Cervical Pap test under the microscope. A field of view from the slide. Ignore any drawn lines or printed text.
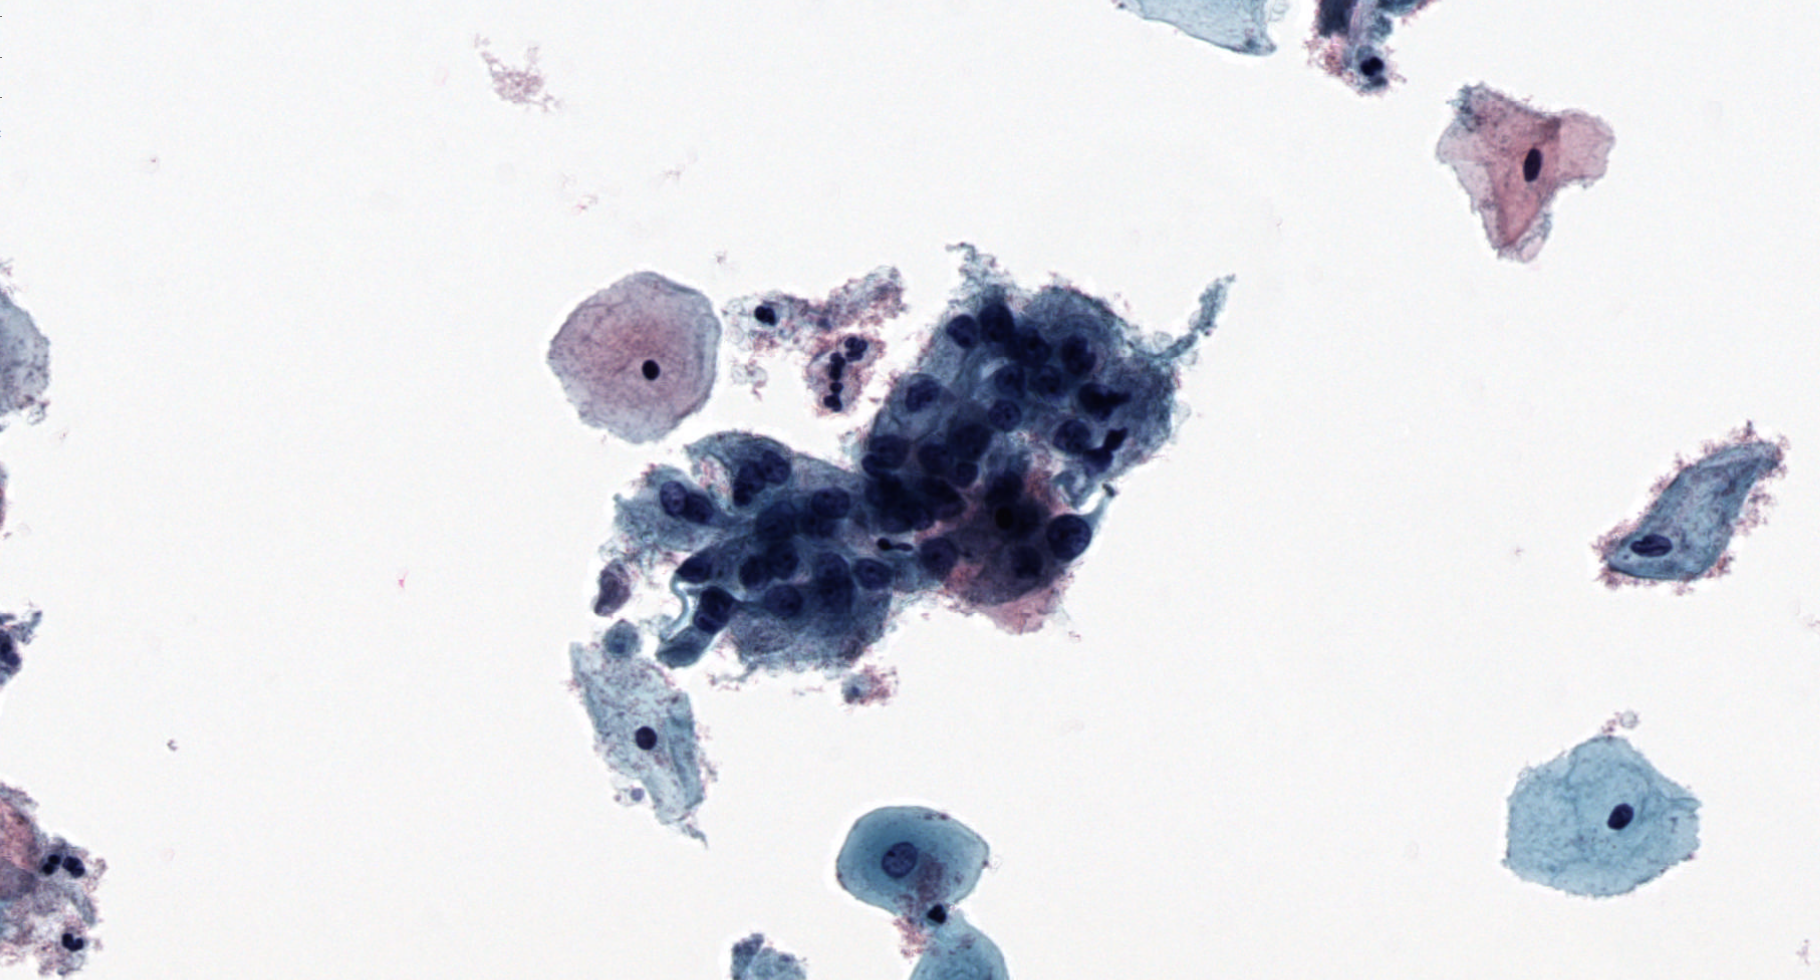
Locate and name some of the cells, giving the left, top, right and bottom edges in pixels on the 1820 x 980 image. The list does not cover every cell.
Endocervical glandular cell(s) at left=576, top=192, right=1333, bottom=742
Trichomonas vaginalis at left=782, top=628, right=938, bottom=757